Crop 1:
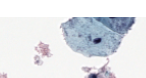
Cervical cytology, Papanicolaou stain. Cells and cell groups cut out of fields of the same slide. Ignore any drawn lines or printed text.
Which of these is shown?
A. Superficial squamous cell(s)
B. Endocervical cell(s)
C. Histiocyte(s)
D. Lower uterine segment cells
A. Superficial squamous cell(s)
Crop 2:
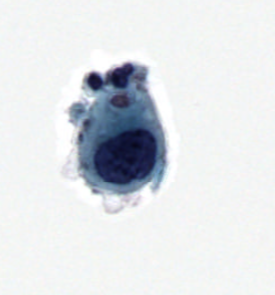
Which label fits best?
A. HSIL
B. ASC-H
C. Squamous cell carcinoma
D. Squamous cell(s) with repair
B. ASC-H